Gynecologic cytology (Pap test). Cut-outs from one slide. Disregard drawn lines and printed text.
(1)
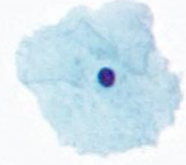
Interpretation: superficial squamous cell(s).
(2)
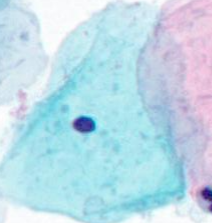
Seen here: superficial squamous cell(s) (category: normal cellular component).
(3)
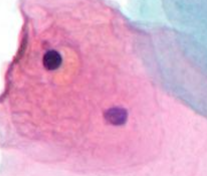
Interpretation: superficial squamous cell(s).
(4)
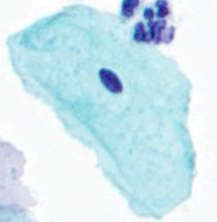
Superficial squamous cell(s).
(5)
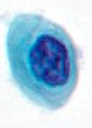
This shows atypical squamous cells, cannot exclude HSIL (ASC-H).
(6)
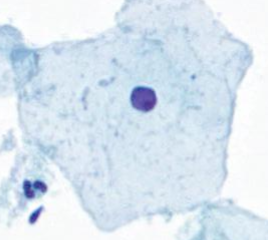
This shows superficial squamous cell(s).
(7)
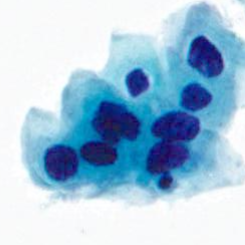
LSIL.
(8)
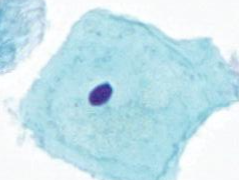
Superficial squamous cell(s). Category: normal cellular component.